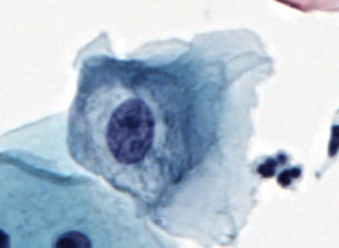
Gynecologic cytology (Pap test).
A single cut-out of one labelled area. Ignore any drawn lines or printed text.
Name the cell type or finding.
LSIL.